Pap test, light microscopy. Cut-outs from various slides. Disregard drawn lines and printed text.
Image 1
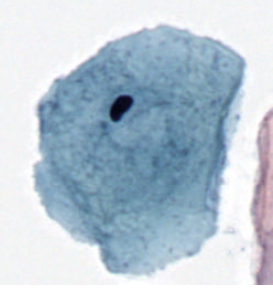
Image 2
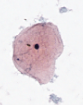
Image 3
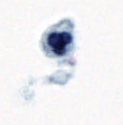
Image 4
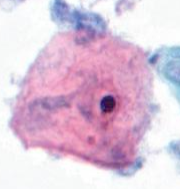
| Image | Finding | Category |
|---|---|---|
| 1 | superficial squamous cell(s) | normal cellular component |
| 2 | superficial squamous cell(s) | normal cellular component |
| 3 | neutrophil(s) | - |
| 4 | superficial squamous cell(s) | normal cellular component |